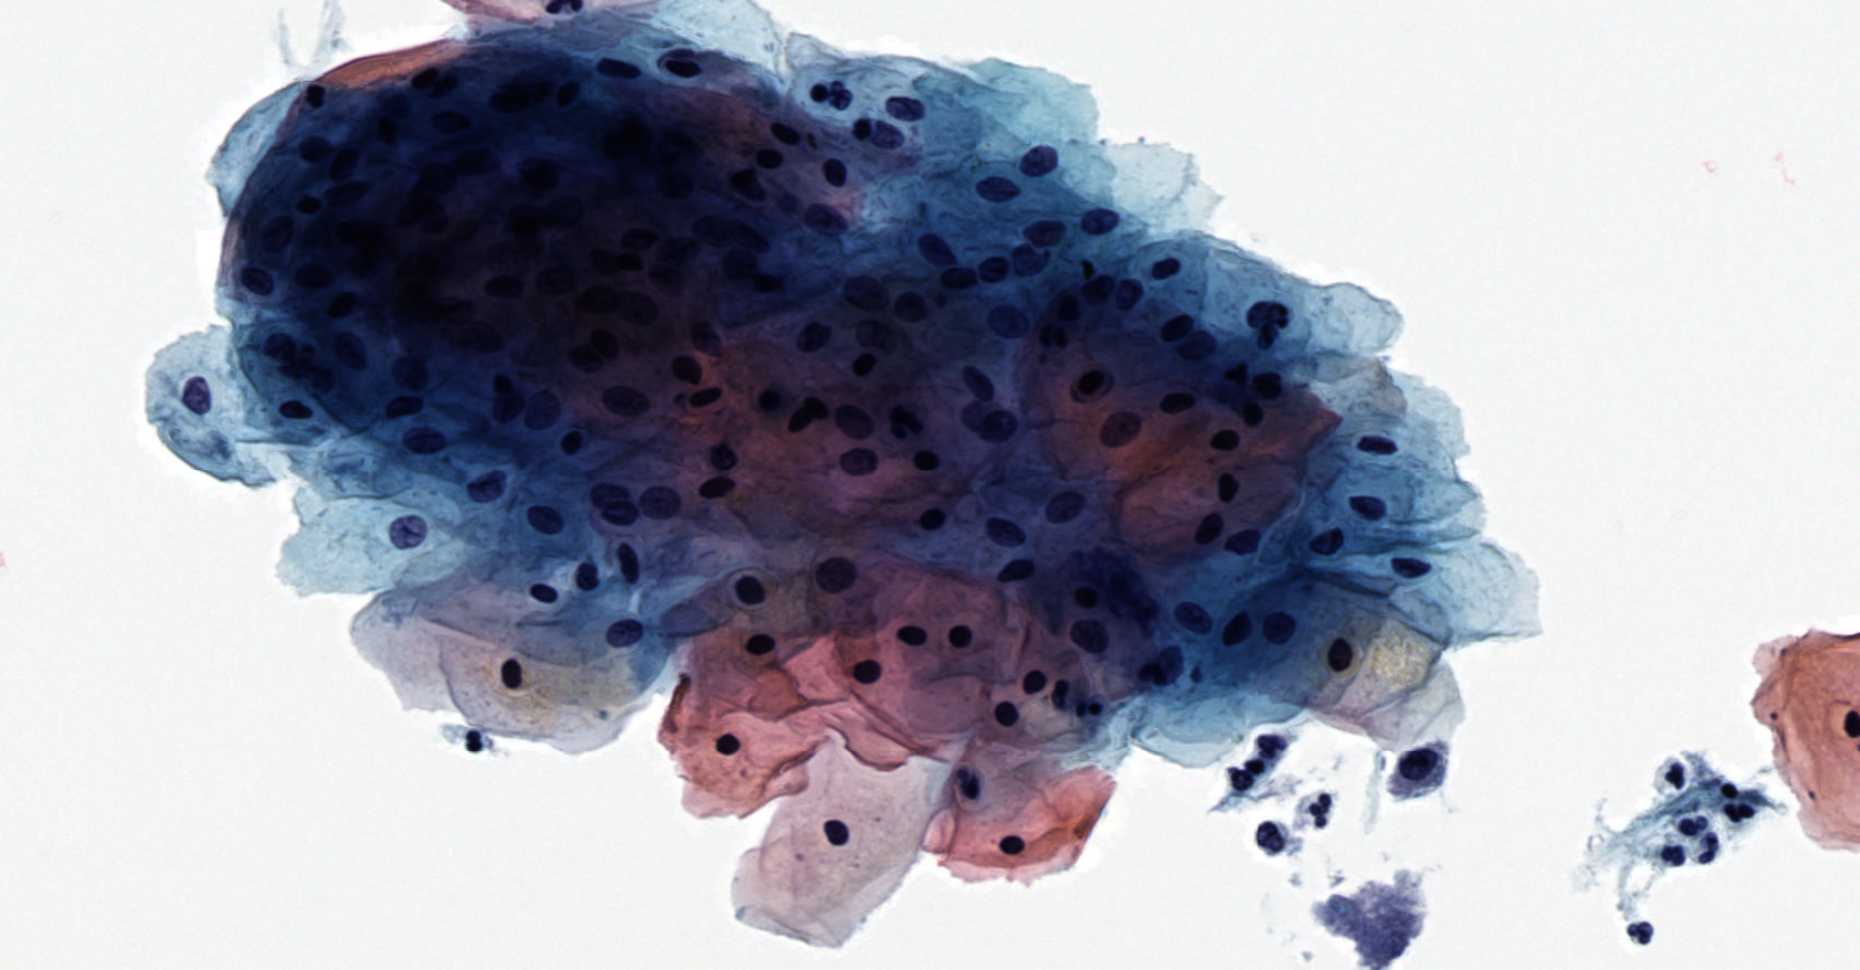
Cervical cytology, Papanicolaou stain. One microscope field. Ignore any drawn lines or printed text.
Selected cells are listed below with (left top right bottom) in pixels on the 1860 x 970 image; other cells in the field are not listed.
1. Intermediate squamous cell(s): (98 313 258 512)
2. Superficial squamous cell(s): (225 536 653 796)
3. Superficial squamous cell(s): (677 674 1029 969)
4. Intermediate squamous cell(s): (699 502 930 643)
5. Intermediate squamous cell(s): (1134 200 1436 399)
6. Squamous cell(s) with repair: (1359 717 1509 818)